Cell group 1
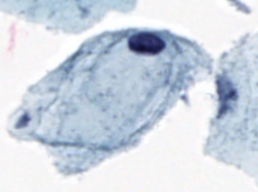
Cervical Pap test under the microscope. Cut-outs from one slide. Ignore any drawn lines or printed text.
{"finding": "intermediate squamous cell(s)", "category": "normal cellular component"}
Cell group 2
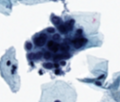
{"finding": "squamous metaplasia", "category": "non-neoplastic finding"}
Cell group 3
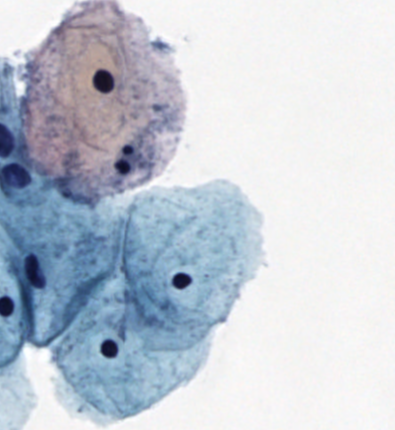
{"finding": "superficial squamous cell(s)", "category": "normal cellular component"}
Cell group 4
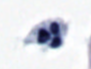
{"finding": "neutrophil(s)"}